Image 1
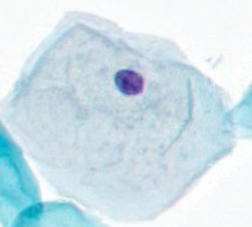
Cervical Pap test under the microscope.
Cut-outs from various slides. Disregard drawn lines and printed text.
This shows superficial squamous cell(s).
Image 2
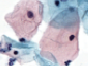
Seen here: superficial squamous cell(s) (category: normal cellular component).
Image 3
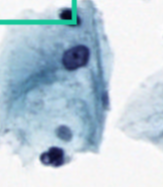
Read as intermediate squamous cell(s).
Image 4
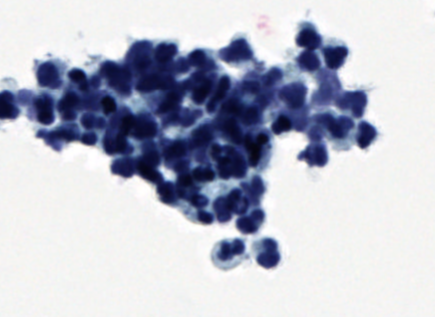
Read as neutrophil(s).
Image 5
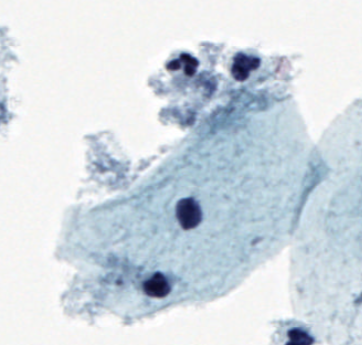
Superficial squamous cell(s).
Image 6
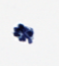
The finding here is neutrophil(s).